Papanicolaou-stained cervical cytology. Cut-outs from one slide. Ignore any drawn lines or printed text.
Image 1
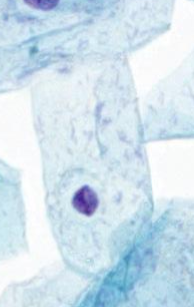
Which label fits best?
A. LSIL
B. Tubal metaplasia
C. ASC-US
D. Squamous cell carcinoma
C. ASC-US
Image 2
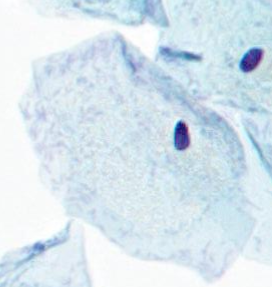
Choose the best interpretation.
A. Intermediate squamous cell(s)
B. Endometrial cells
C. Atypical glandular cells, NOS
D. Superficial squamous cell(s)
D. Superficial squamous cell(s)